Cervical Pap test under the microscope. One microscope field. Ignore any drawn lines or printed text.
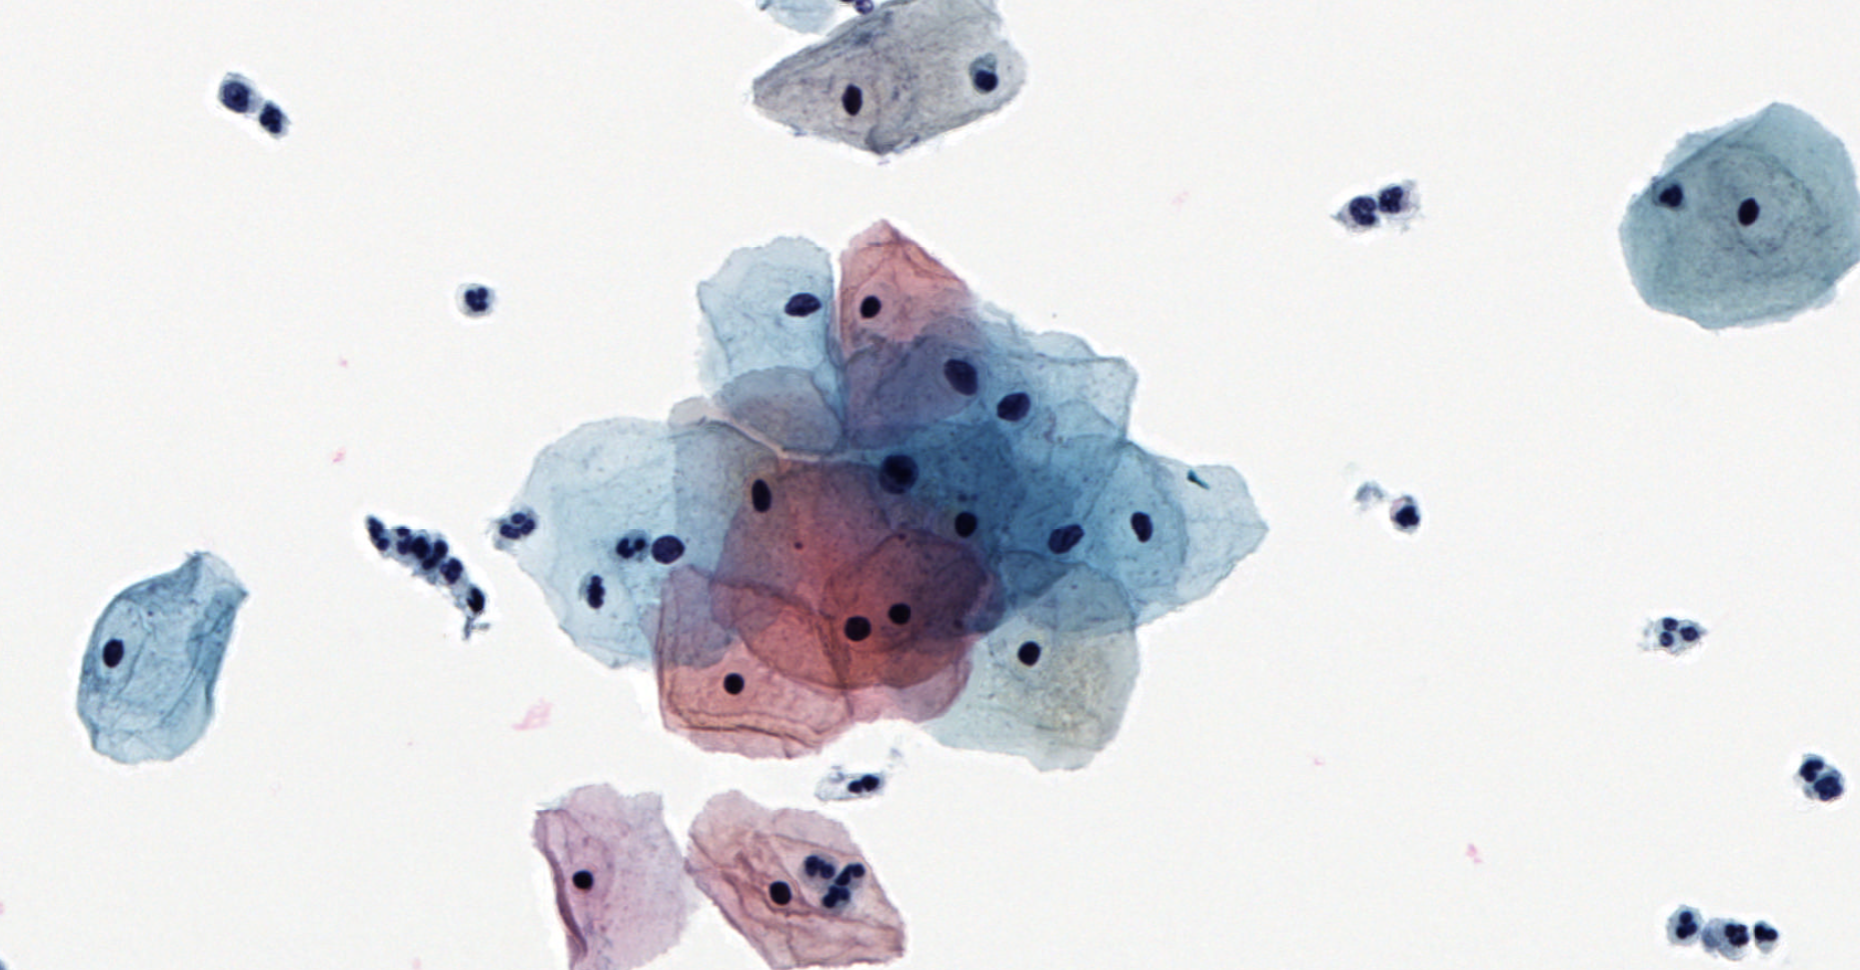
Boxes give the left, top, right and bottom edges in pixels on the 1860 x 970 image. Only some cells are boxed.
1. Superficial squamous cell(s): left=0, top=501, right=306, bottom=801
2. Superficial squamous cell(s): left=1569, top=86, right=1860, bottom=362